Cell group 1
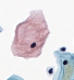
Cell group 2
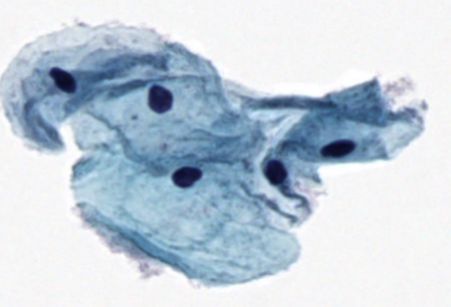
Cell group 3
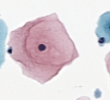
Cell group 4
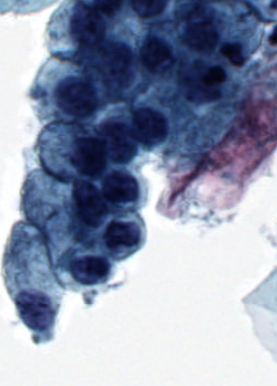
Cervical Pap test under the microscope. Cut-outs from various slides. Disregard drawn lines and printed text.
Cell group 1: superficial squamous cell(s)
Cell group 2: superficial squamous cell(s)
Cell group 3: superficial squamous cell(s)
Cell group 4: endocervical glandular cell(s)